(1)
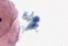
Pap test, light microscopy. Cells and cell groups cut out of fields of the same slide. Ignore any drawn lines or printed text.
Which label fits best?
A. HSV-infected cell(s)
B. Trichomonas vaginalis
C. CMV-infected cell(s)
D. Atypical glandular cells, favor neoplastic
B. Trichomonas vaginalis
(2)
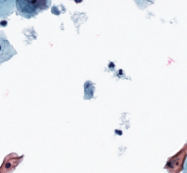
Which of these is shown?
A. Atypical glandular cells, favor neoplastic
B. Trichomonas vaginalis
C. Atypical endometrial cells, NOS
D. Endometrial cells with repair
B. Trichomonas vaginalis